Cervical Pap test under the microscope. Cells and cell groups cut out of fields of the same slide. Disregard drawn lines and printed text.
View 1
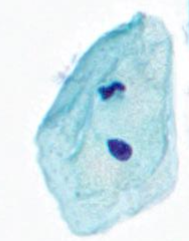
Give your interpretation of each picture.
The finding here is superficial squamous cell(s).
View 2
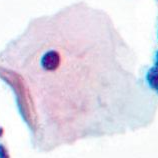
This shows superficial squamous cell(s).
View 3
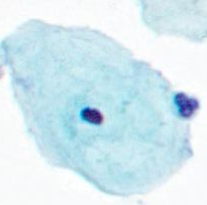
Superficial squamous cell(s). Category: normal cellular component.
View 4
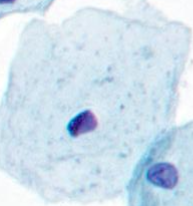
Read as intermediate squamous cell(s).